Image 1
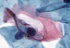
Pap test, light microscopy.
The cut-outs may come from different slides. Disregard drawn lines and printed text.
{"finding": "LSIL", "category": "epithelial cell abnormality, squamous"}
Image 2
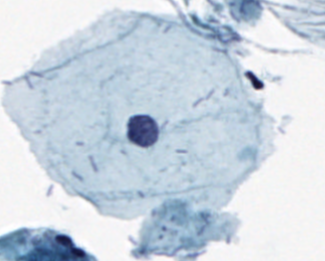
{"finding": "intermediate squamous cell(s)", "category": "normal cellular component"}
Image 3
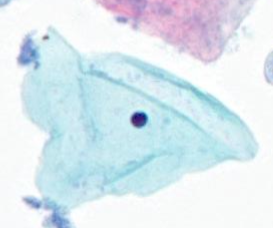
{"finding": "intermediate squamous cell(s)", "category": "normal cellular component"}
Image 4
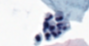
{"finding": "neutrophil(s)"}
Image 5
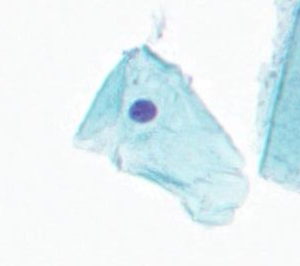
{"finding": "intermediate squamous cell(s)", "category": "normal cellular component"}